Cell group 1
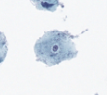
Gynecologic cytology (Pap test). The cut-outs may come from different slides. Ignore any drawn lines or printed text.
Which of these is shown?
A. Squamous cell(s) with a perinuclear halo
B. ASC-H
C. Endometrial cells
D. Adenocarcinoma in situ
A. Squamous cell(s) with a perinuclear halo
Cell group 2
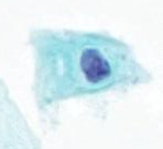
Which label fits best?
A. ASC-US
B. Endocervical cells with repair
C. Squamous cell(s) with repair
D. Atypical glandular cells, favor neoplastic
A. ASC-US
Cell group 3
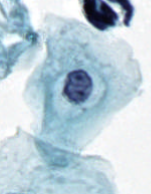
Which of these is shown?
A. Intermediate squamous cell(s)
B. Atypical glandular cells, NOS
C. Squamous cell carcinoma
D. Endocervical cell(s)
A. Intermediate squamous cell(s)